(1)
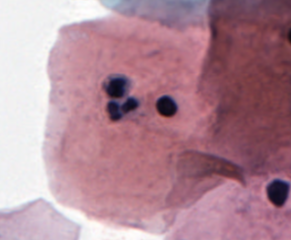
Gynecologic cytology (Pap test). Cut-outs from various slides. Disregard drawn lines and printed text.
Finding: superficial squamous cell(s)
Category: normal cellular component
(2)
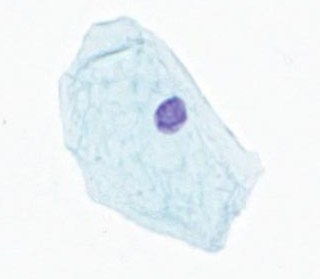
Finding: intermediate squamous cell(s)
Category: normal cellular component
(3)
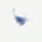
Finding: Trichomonas vaginalis
Category: organism
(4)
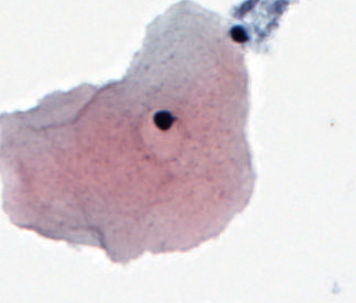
Finding: superficial squamous cell(s)
Category: normal cellular component